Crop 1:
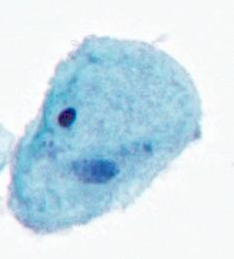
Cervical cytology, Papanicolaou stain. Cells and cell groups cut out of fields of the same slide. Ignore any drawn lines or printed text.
Seen here: superficial squamous cell(s) (category: normal cellular component).
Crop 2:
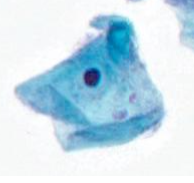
Superficial squamous cell(s).
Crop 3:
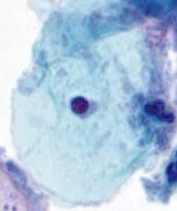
Superficial squamous cell(s).